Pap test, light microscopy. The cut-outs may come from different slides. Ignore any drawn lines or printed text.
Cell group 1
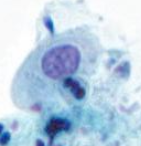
Seen here: intermediate squamous cell(s) (category: normal cellular component).
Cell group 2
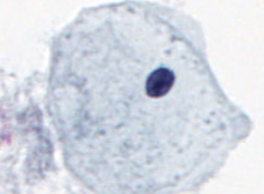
Intermediate squamous cell(s). Category: normal cellular component.
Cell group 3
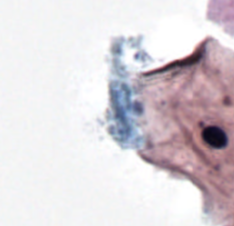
Interpretation: superficial squamous cell(s).